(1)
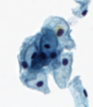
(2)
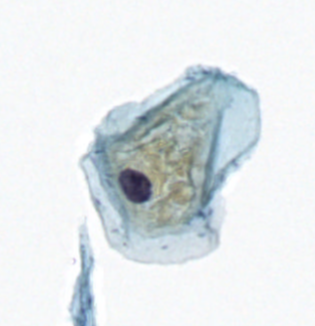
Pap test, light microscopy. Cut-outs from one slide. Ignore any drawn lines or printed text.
Image 1: ASC-US
Image 2: intermediate squamous cell(s)